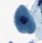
Papanicolaou-stained cervical cytology.
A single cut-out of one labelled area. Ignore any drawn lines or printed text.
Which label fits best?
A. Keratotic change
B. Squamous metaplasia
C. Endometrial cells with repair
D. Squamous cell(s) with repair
B. Squamous metaplasia